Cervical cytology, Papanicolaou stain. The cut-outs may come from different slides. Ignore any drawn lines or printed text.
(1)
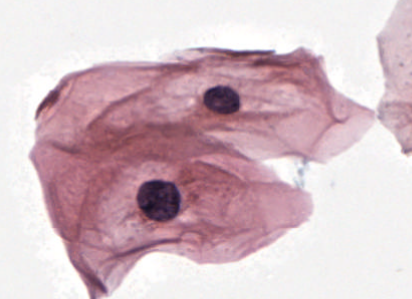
Superficial squamous cell(s).
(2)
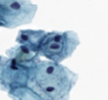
The finding here is atypical squamous cells of undetermined significance (ASC-US).
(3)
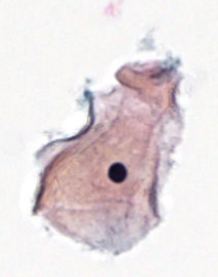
Superficial squamous cell(s).
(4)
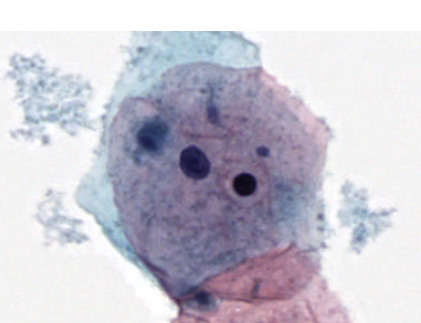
Gardnerella vaginalis (shift in flora suggestive of bacterial vaginosis).
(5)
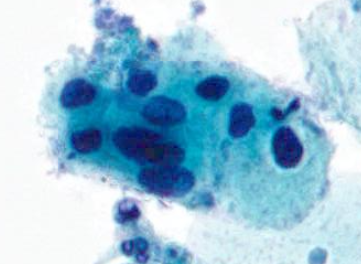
The finding here is LSIL.